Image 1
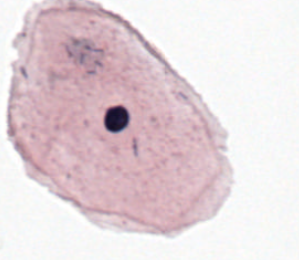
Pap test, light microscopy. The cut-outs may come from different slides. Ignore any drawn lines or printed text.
Finding: superficial squamous cell(s)
Category: normal cellular component
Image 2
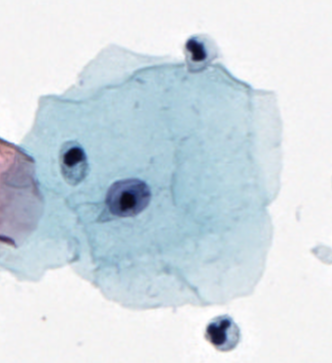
Finding: intermediate squamous cell(s)
Category: normal cellular component
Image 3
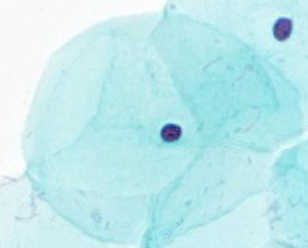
Finding: superficial squamous cell(s)
Category: normal cellular component
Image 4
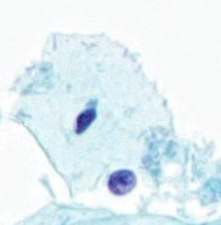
Finding: atypical squamous cells of undetermined significance (ASC-US)
Category: epithelial cell abnormality, squamous